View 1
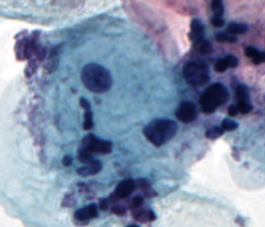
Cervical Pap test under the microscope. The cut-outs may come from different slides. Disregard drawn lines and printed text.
Finding: intermediate squamous cell(s)
Category: normal cellular component
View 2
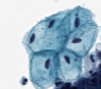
Finding: intermediate squamous cell(s)
Category: normal cellular component
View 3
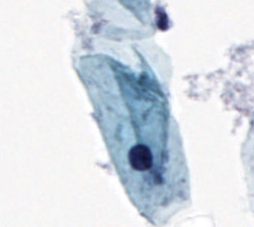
Finding: intermediate squamous cell(s)
Category: normal cellular component